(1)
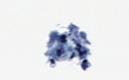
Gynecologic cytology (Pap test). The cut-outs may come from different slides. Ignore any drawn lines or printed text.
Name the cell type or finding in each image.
This shows neutrophil(s).
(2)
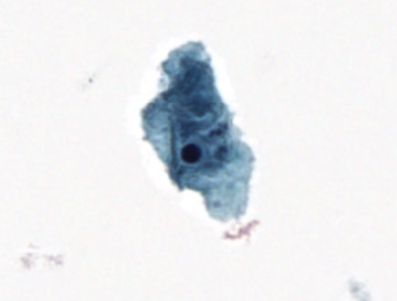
Seen here: superficial squamous cell(s) (category: normal cellular component).
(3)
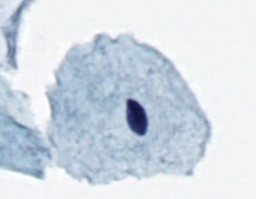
Seen here: superficial squamous cell(s) (category: normal cellular component).
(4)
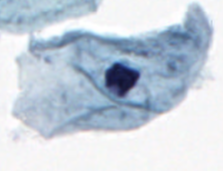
Interpretation: superficial squamous cell(s).